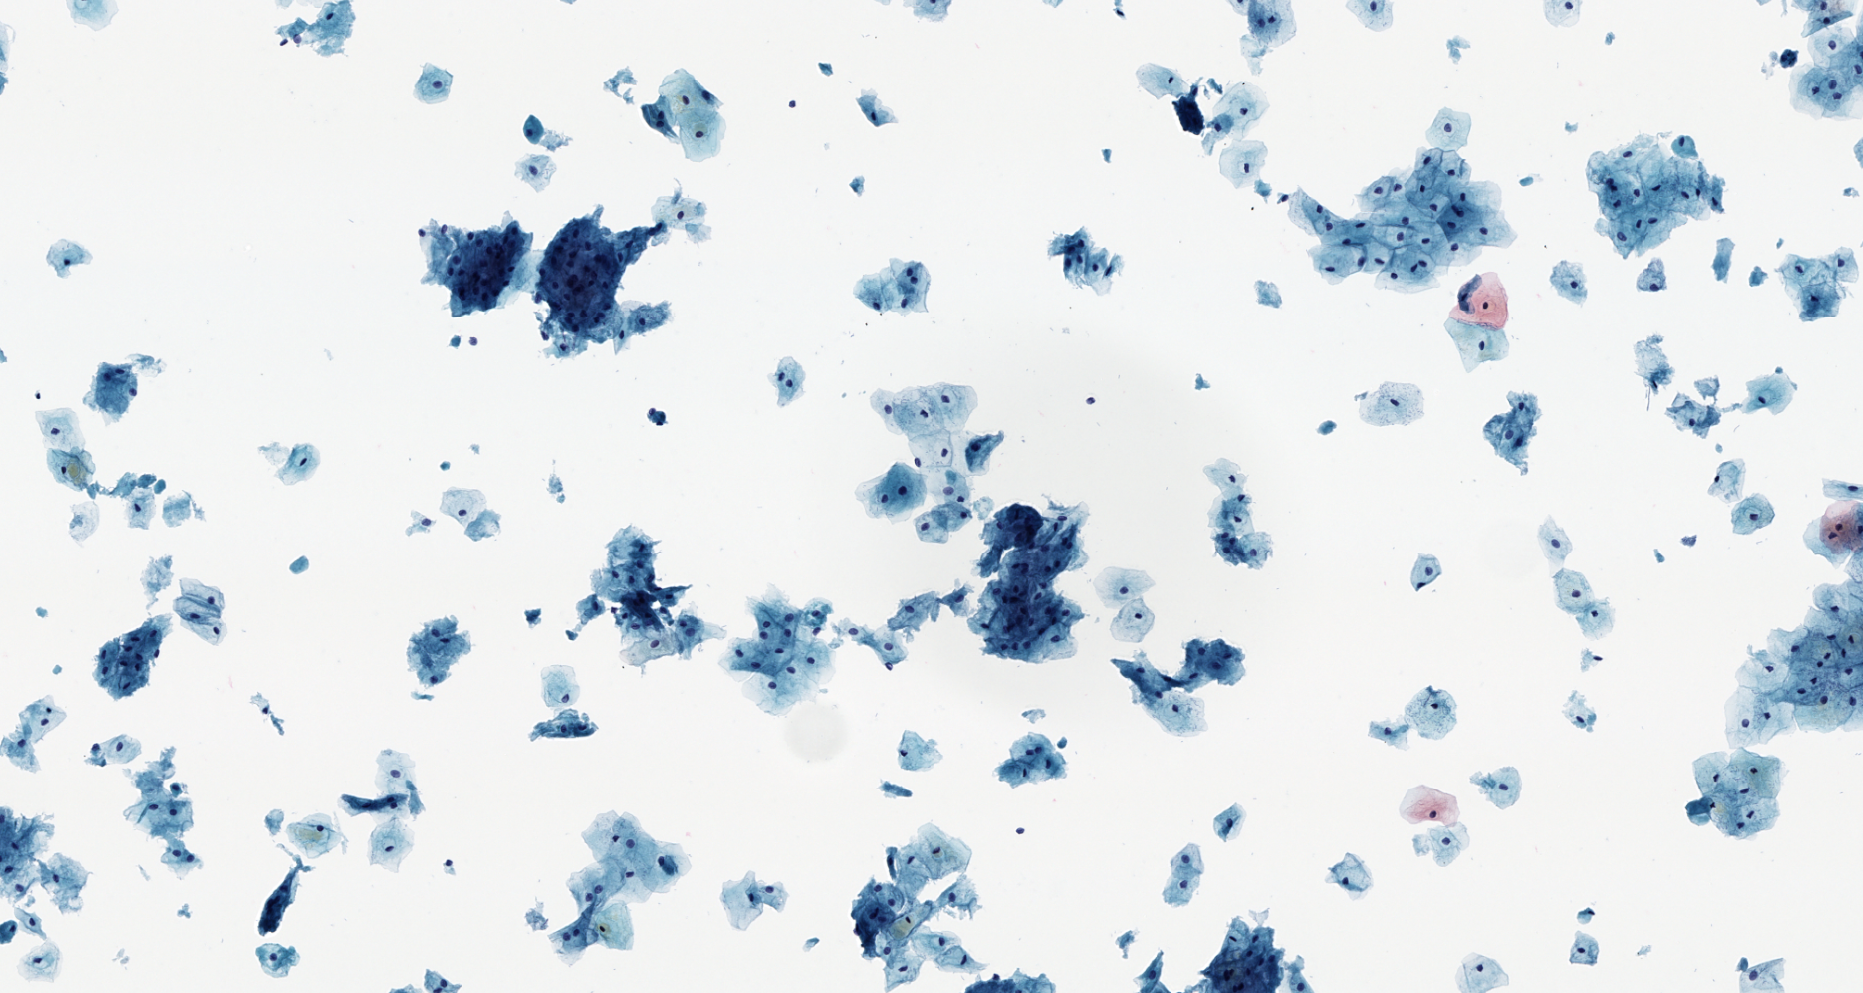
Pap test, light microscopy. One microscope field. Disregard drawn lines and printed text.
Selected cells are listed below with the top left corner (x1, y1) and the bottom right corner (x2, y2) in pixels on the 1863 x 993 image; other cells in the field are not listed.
Superficial squamous cell(s) at x1=646, y1=56, x2=745, y2=183
Intermediate squamous cell(s) at x1=845, y1=362, x2=1004, y2=537
Superficial squamous cell(s) at x1=1388, y1=765, x2=1481, y2=848
Superficial squamous cell(s) at x1=1450, y1=263, x2=1521, y2=337
Candida spp. at x1=1627, y1=345, x2=1678, y2=421